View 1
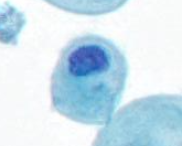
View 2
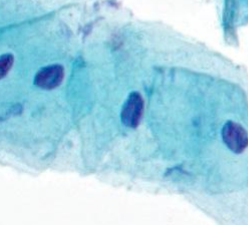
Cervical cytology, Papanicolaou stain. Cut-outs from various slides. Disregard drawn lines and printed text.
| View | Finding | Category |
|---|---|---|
| 1 | squamous metaplasia | non-neoplastic finding |
| 2 | intermediate squamous cell(s) | normal cellular component |